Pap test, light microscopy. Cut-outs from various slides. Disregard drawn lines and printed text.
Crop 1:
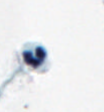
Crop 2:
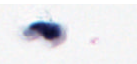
Crop 1: neutrophil(s)
Crop 2: neutrophil(s)